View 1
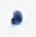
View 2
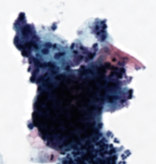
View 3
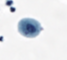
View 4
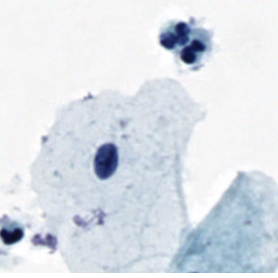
Papanicolaou-stained cervical cytology.
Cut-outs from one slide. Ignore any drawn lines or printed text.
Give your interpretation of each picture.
View 1: squamous metaplasia
View 2: endometrial cells
View 3: squamous metaplasia
View 4: intermediate squamous cell(s)